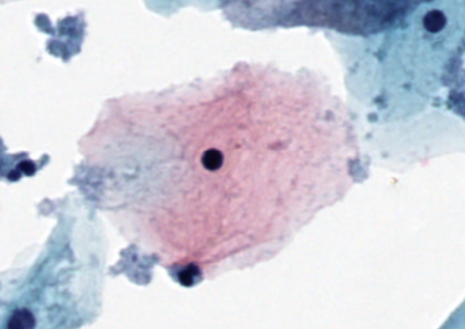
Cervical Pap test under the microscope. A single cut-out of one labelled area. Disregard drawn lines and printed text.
Read as Gardnerella vaginalis (shift in flora suggestive of bacterial vaginosis).